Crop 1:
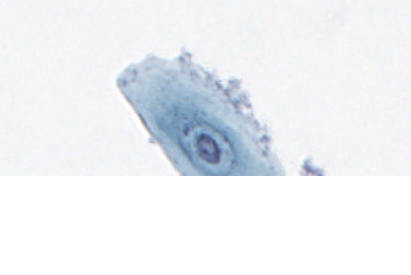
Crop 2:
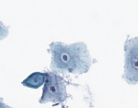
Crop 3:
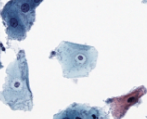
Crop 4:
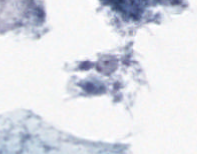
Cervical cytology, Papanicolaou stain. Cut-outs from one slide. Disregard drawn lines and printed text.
Crop 1: squamous cell(s) with a perinuclear halo
Crop 2: squamous cell(s) with a perinuclear halo
Crop 3: squamous cell(s) with a perinuclear halo
Crop 4: Trichomonas vaginalis